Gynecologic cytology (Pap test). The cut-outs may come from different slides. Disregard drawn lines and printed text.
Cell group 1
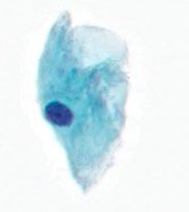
Finding: intermediate squamous cell(s)
Category: normal cellular component
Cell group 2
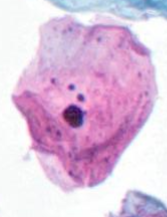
Finding: superficial squamous cell(s)
Category: normal cellular component
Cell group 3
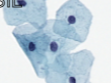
Finding: intermediate squamous cell(s)
Category: normal cellular component